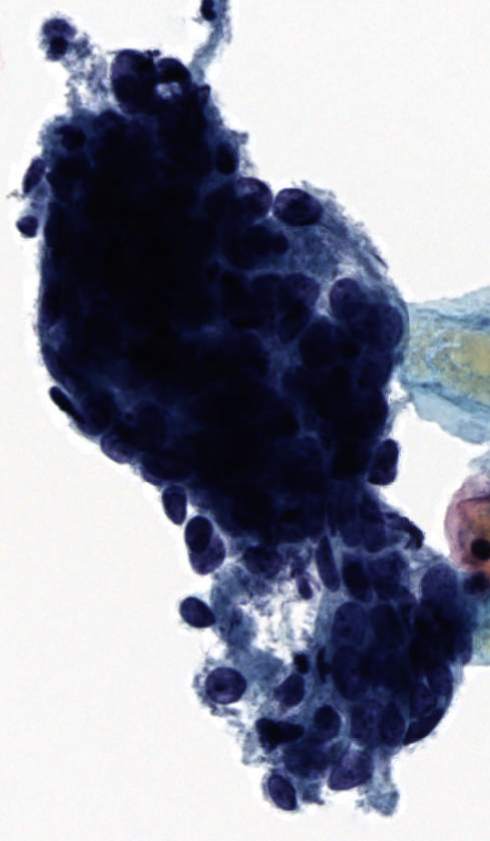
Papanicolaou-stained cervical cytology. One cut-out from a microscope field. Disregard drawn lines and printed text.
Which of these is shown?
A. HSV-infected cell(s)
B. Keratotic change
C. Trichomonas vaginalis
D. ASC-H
D. ASC-H